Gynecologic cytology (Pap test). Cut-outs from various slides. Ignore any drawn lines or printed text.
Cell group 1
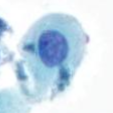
Interpretation: atypical squamous cells of undetermined significance (ASC-US).
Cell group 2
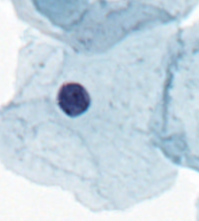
Intermediate squamous cell(s).
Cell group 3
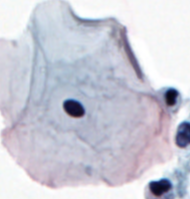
The finding here is superficial squamous cell(s).
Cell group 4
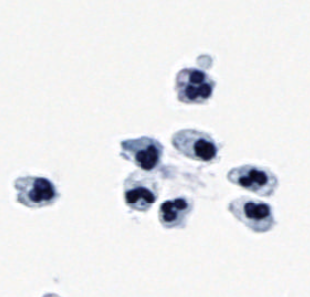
Read as neutrophil(s).
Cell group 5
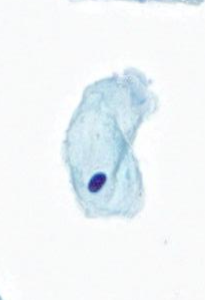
Superficial squamous cell(s).
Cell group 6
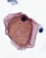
Superficial squamous cell(s).
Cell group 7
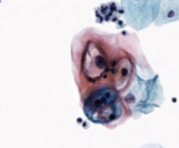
Interpretation: LSIL.
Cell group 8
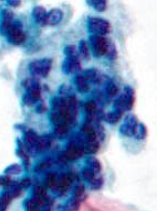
The finding here is neutrophil(s).